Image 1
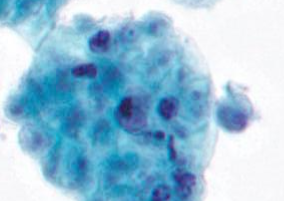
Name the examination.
Pap test, light microscopy.
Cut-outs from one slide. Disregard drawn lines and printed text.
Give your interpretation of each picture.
Read as Trichomonas vaginalis.
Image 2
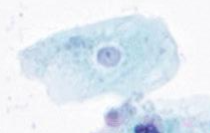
This shows intermediate squamous cell(s).
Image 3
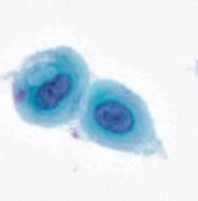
Read as squamous metaplasia.
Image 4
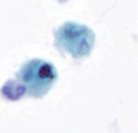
Trichomonas vaginalis. Category: organism.
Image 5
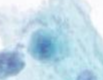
Trichomonas vaginalis.
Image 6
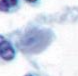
This shows Trichomonas vaginalis.